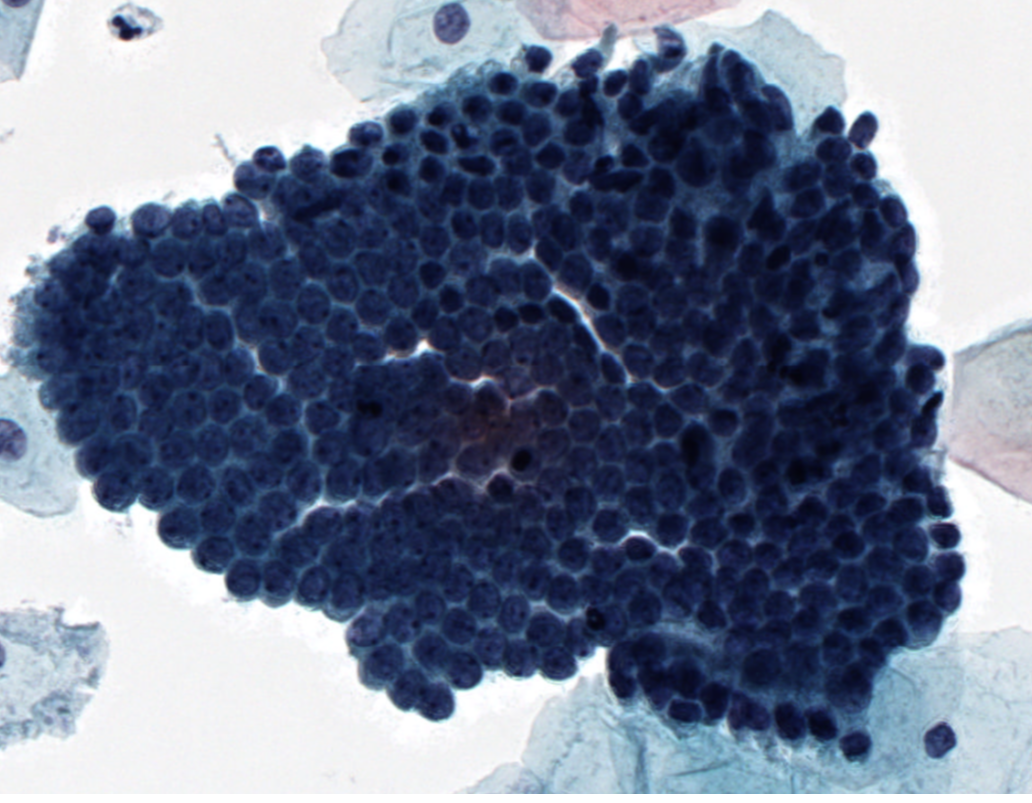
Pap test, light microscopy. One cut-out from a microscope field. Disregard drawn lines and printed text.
{"finding": "endocervical cell(s)", "category": "normal cellular component"}